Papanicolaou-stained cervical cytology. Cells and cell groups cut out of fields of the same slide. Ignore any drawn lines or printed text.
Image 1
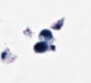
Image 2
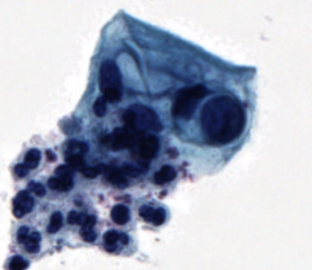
Image 1: ASC-H
Image 2: ASC-US